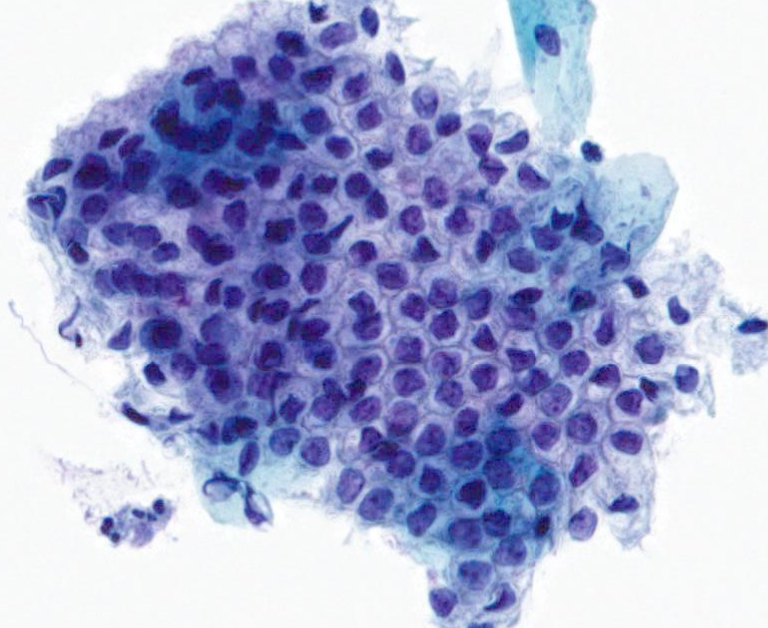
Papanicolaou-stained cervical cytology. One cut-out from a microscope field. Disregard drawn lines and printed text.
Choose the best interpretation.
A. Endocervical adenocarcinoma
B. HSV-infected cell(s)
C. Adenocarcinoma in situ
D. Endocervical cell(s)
D. Endocervical cell(s)